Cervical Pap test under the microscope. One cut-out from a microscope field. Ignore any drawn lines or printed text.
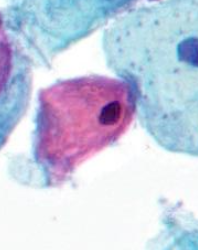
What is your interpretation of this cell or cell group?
Superficial squamous cell(s).